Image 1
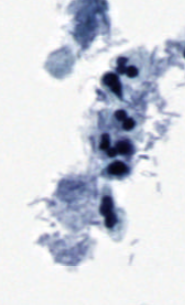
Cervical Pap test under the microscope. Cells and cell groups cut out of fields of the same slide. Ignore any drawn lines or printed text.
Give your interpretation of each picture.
This shows polymorphonuclear neutrophil(s).
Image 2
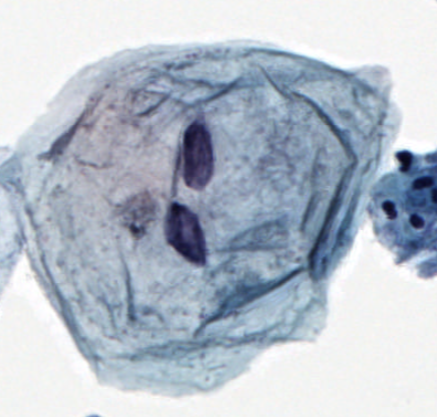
The finding here is intermediate squamous cell(s).